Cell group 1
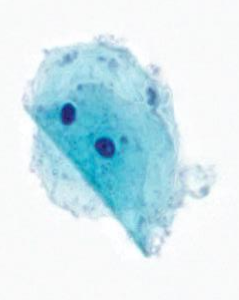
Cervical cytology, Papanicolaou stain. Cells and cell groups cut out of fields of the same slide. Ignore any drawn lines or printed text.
Finding: superficial squamous cell(s)
Category: normal cellular component
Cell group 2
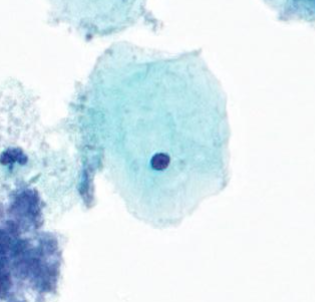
Finding: superficial squamous cell(s)
Category: normal cellular component
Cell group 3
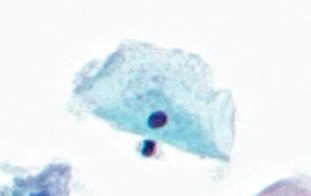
Finding: superficial squamous cell(s)
Category: normal cellular component
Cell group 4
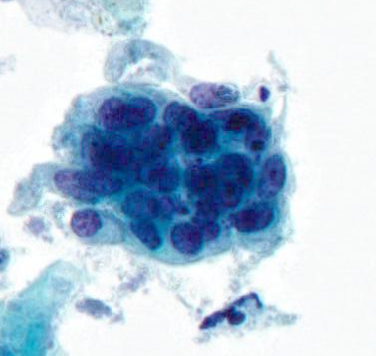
Finding: endocervical cell(s)
Category: normal cellular component